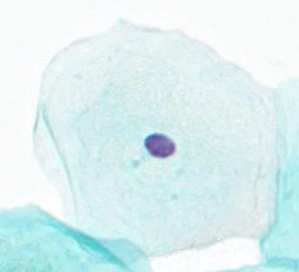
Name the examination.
Cervical cytology, Papanicolaou stain.
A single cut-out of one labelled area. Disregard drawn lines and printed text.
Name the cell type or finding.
Read as superficial squamous cell(s).